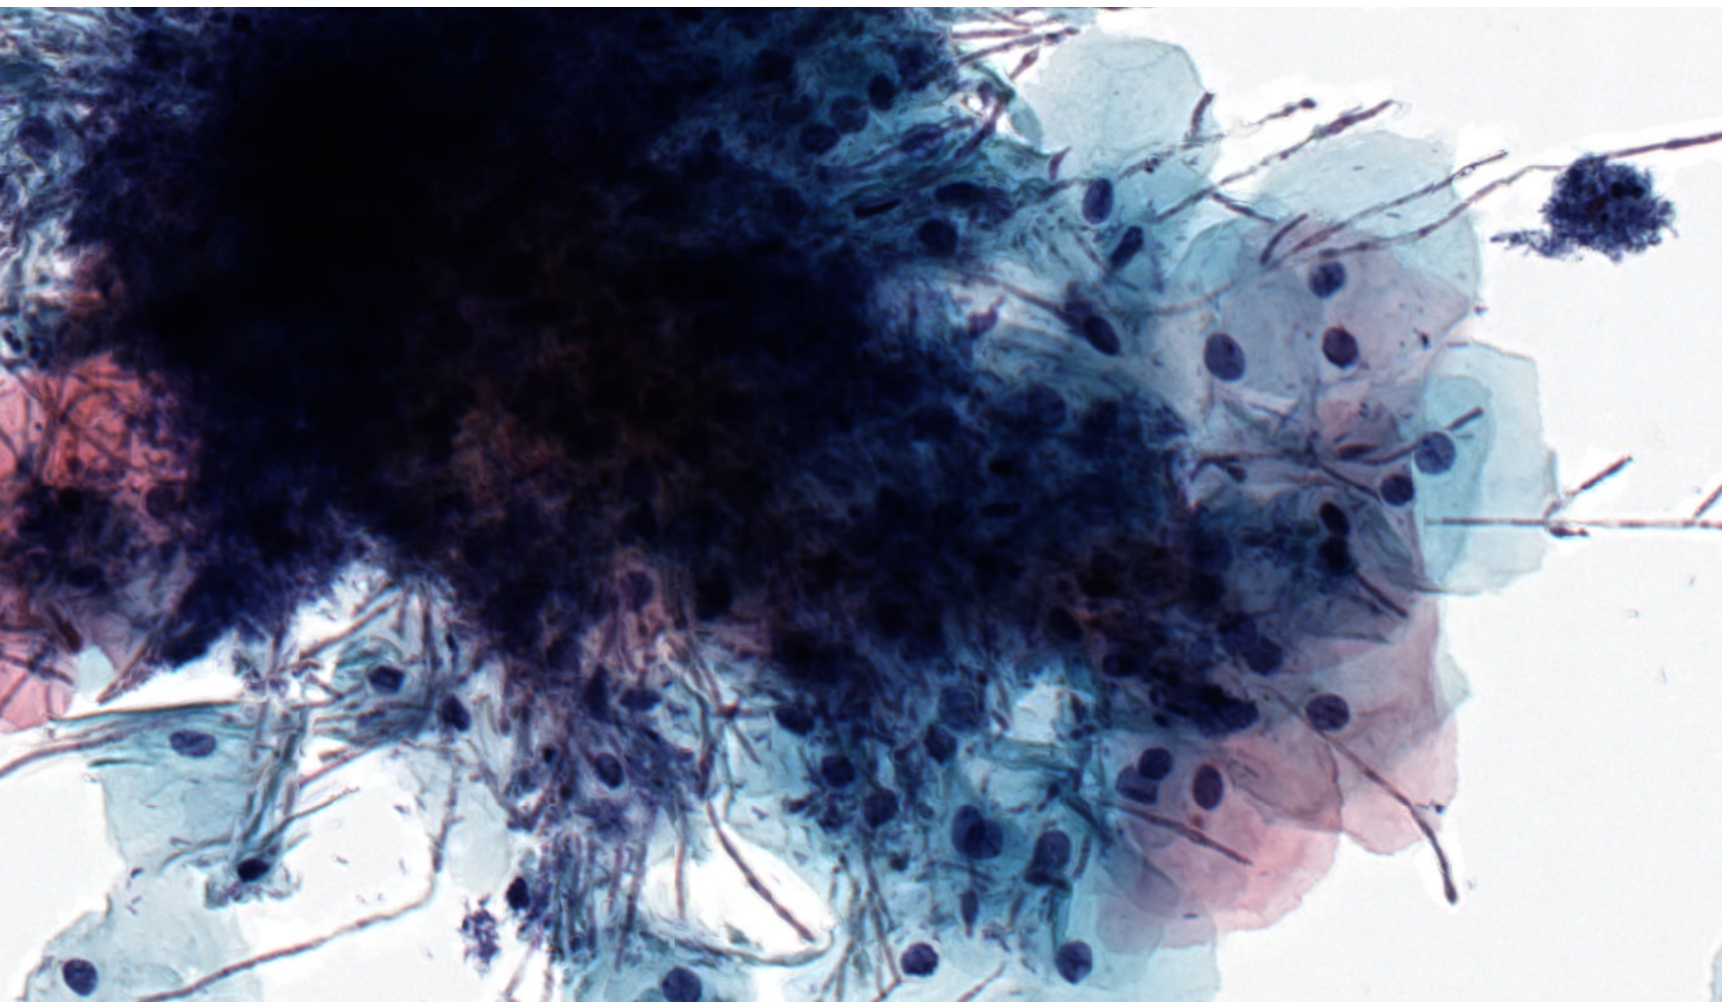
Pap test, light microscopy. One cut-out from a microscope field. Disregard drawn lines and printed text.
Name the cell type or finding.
Seen here: Candida spp. (category: organism).